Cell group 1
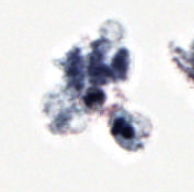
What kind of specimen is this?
Cervical Pap test under the microscope.
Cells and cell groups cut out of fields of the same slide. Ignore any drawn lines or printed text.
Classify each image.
This shows neutrophil(s).
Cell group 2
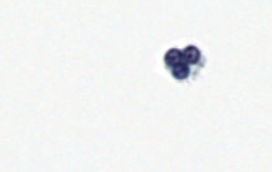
Read as neutrophil(s).